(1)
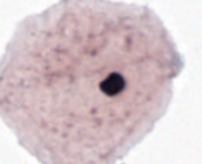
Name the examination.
Cervical Pap test under the microscope.
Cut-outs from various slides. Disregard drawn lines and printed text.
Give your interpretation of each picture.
The finding here is superficial squamous cell(s).
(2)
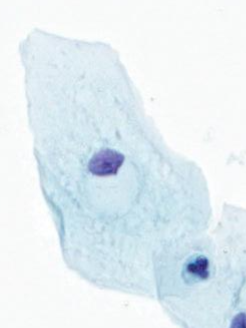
Interpretation: intermediate squamous cell(s).